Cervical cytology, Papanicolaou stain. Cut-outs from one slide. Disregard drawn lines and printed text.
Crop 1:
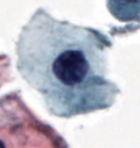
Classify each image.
The finding here is intermediate squamous cell(s).
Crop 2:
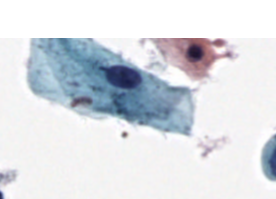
The finding here is intermediate squamous cell(s).
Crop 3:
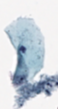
The finding here is superficial squamous cell(s).
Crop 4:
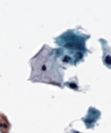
Read as intermediate squamous cell(s).
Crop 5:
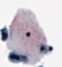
Read as superficial squamous cell(s).
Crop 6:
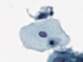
Interpretation: intermediate squamous cell(s).